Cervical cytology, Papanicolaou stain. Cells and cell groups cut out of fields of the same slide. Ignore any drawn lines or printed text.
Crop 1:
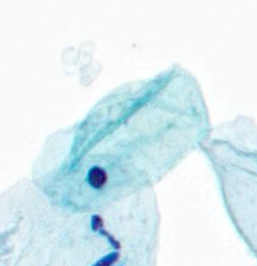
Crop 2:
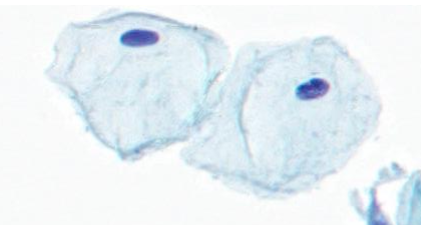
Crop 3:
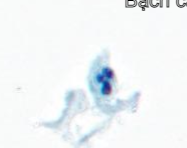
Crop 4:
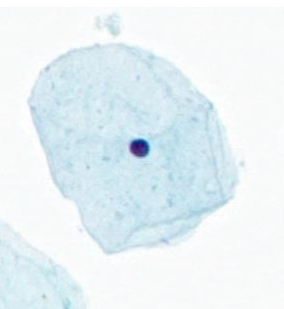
Crop 1: superficial squamous cell(s)
Crop 2: superficial squamous cell(s)
Crop 3: neutrophil(s)
Crop 4: superficial squamous cell(s)